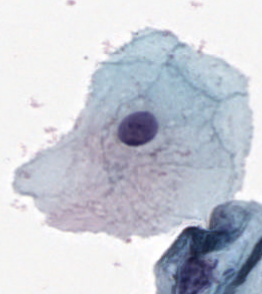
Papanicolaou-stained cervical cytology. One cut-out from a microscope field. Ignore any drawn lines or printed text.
Intermediate squamous cell(s).